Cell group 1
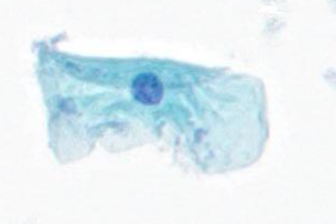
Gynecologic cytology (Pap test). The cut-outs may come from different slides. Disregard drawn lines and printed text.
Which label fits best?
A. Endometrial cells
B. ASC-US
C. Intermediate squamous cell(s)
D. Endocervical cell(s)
C. Intermediate squamous cell(s)
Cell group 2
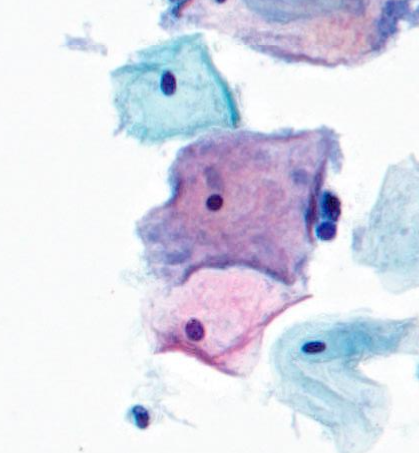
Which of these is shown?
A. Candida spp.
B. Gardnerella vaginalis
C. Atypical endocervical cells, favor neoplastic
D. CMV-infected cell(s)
B. Gardnerella vaginalis